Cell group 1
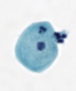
Cervical cytology, Papanicolaou stain.
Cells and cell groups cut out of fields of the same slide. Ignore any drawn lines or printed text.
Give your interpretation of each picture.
The finding here is parabasal cell(s).
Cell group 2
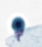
Basal cell(s).
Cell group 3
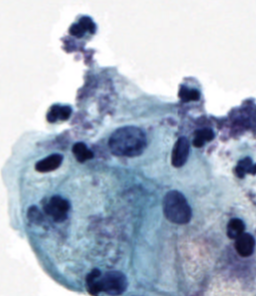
Interpretation: intermediate squamous cell(s).
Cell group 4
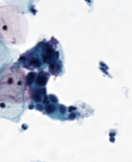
This shows squamous metaplasia.
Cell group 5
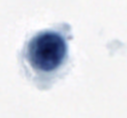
Interpretation: histiocyte(s).
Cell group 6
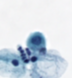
The finding here is parabasal cell(s).